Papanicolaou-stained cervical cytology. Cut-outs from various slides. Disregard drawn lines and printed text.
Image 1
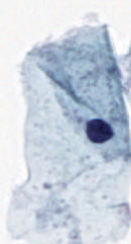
{"finding": "intermediate squamous cell(s)", "category": "normal cellular component"}
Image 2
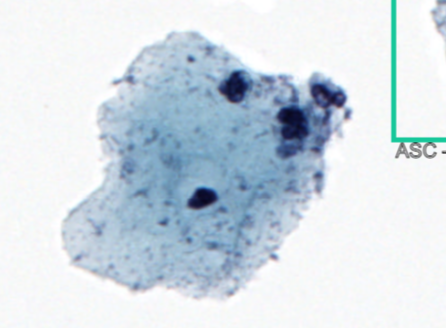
{"finding": "superficial squamous cell(s)", "category": "normal cellular component"}
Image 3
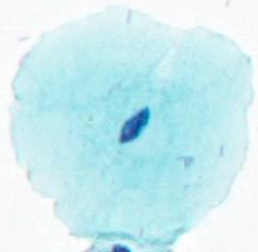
{"finding": "superficial squamous cell(s)", "category": "normal cellular component"}
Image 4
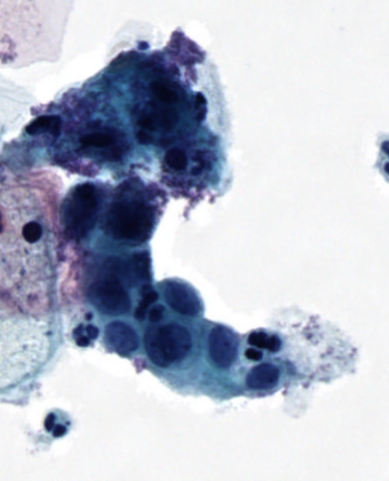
{"finding": "squamous metaplasia", "category": "non-neoplastic finding"}
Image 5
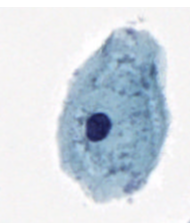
{"finding": "intermediate squamous cell(s)", "category": "normal cellular component"}